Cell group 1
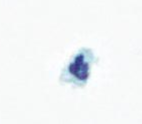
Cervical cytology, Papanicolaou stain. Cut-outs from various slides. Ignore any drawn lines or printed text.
Finding: polymorphonuclear neutrophil(s)
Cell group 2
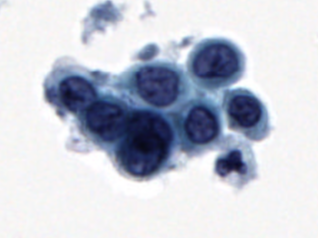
Finding: high-grade squamous intraepithelial lesion (HSIL)
Category: epithelial cell abnormality, squamous